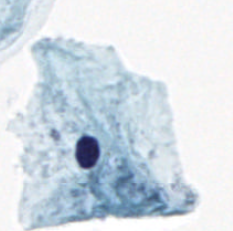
Papanicolaou-stained cervical cytology.
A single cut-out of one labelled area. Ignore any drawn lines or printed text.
This shows intermediate squamous cell(s).